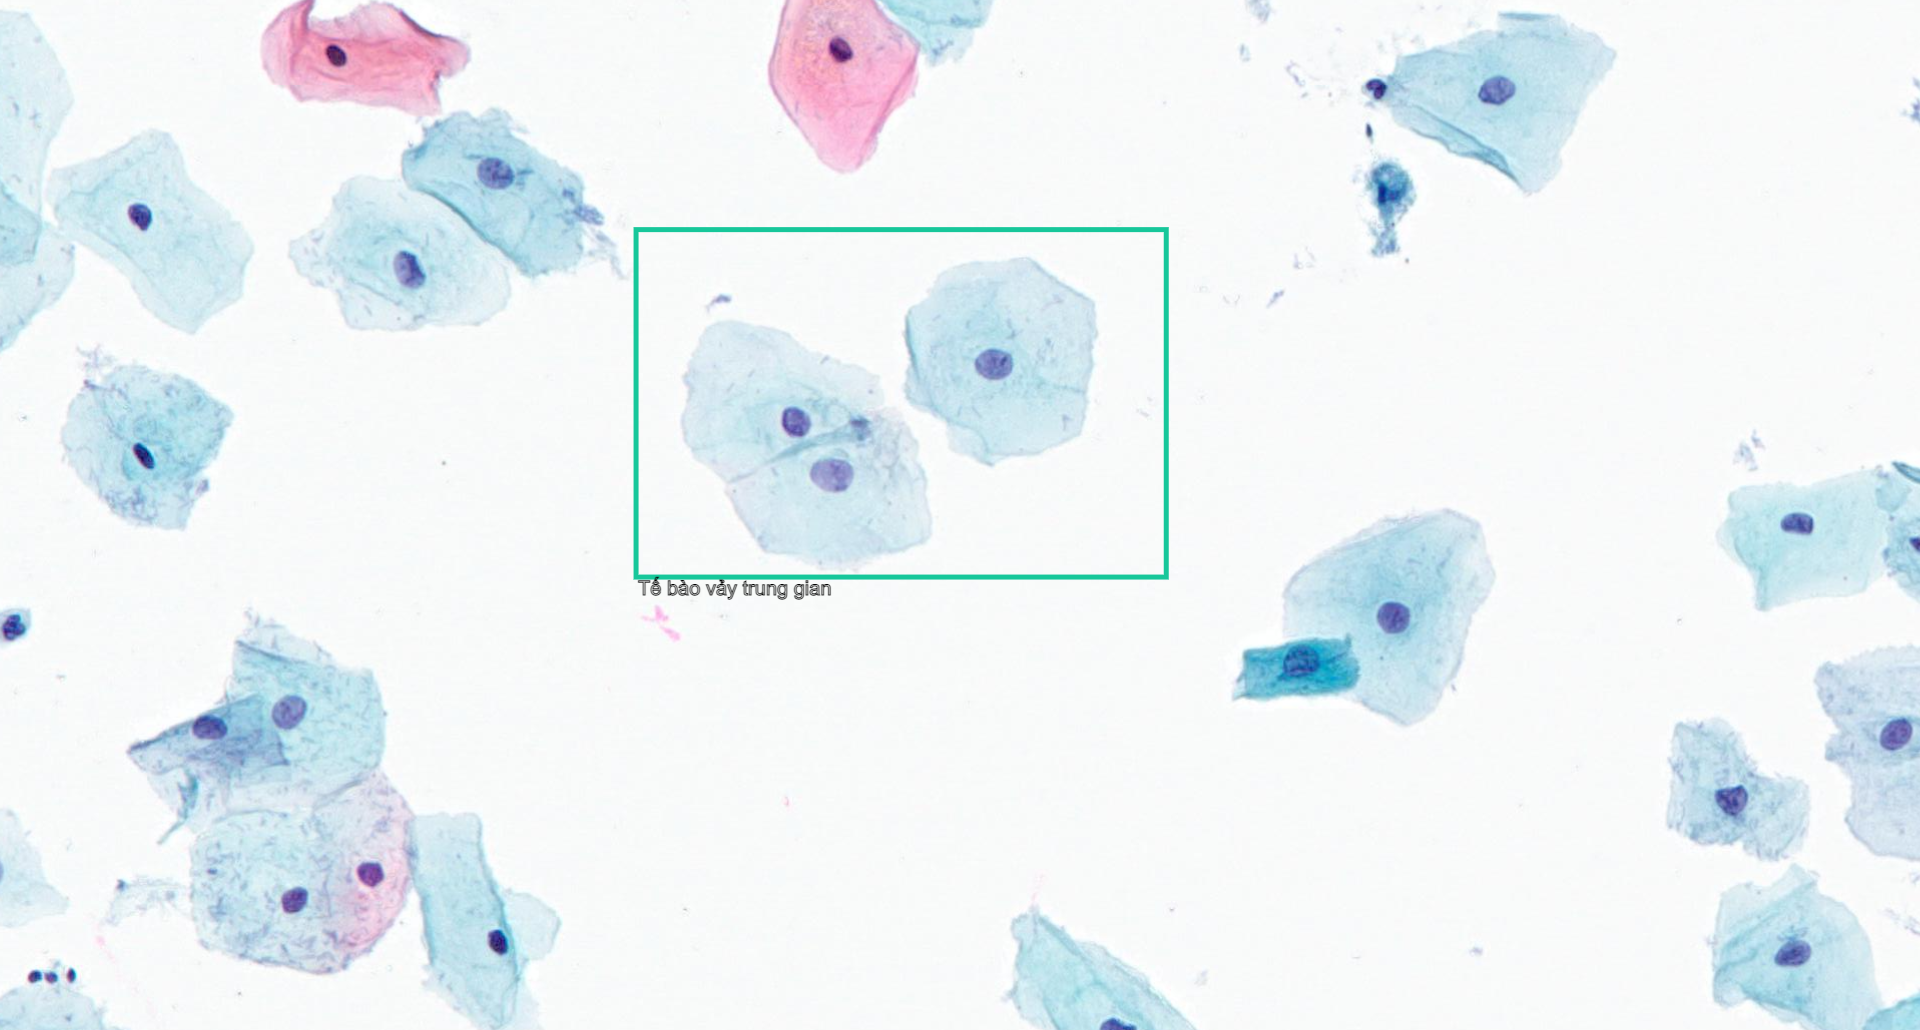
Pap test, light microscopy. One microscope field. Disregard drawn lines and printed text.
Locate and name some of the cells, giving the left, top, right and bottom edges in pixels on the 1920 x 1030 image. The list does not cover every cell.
Intermediate squamous cell(s) at left=86, top=633, right=435, bottom=994
Intermediate squamous cell(s) at left=255, top=103, right=609, bottom=376
Intermediate squamous cell(s) at left=636, top=230, right=1166, bottom=577
Squamous metaplasia at left=1205, top=595, right=1383, bottom=771
Intermediate squamous cell(s) at left=1329, top=0, right=1651, bottom=232
Intermediate squamous cell(s) at left=1615, top=676, right=1823, bottom=884